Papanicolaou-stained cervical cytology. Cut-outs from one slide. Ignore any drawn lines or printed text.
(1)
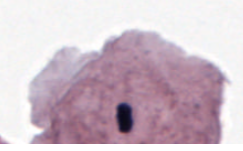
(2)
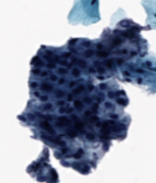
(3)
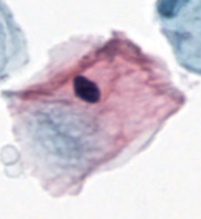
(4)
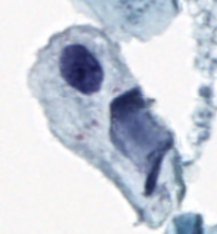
Image 1: superficial squamous cell(s)
Image 2: endocervical glandular cell(s)
Image 3: superficial squamous cell(s)
Image 4: ASC-US